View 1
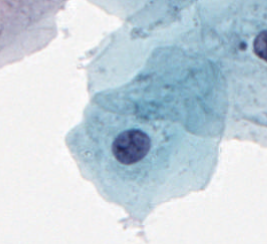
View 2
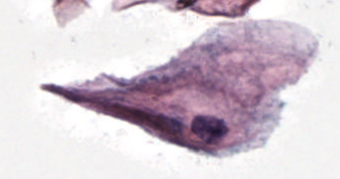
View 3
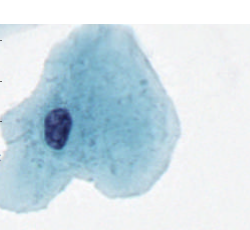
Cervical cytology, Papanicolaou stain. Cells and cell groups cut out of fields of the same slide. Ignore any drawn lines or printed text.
View 1: intermediate squamous cell(s)
View 2: superficial squamous cell(s)
View 3: intermediate squamous cell(s)